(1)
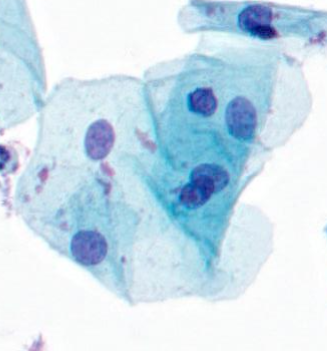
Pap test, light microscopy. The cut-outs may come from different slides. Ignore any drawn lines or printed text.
Seen here: intermediate squamous cell(s) (category: normal cellular component).
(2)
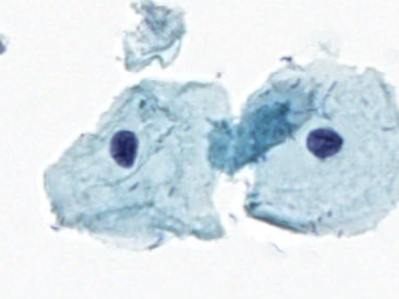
Read as intermediate squamous cell(s).
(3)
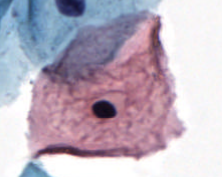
Superficial squamous cell(s). Category: normal cellular component.
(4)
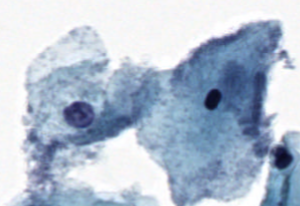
Seen here: shift in flora suggestive of bacterial vaginosis (category: organism).
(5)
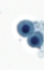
Read as parabasal cell(s).
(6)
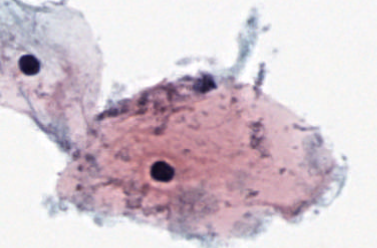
This shows superficial squamous cell(s).